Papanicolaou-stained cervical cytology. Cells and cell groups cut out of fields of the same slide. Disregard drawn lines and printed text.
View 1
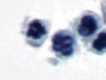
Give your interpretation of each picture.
This shows neutrophil(s).
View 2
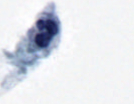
This shows neutrophil(s).
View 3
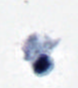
Neutrophil(s).
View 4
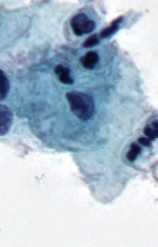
Read as intermediate squamous cell(s).